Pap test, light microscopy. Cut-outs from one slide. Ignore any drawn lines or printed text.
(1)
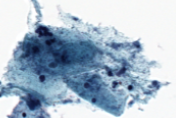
Gardnerella vaginalis (shift in flora suggestive of bacterial vaginosis). Category: organism.
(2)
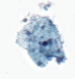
Seen here: Gardnerella vaginalis (shift in flora suggestive of bacterial vaginosis) (category: organism).
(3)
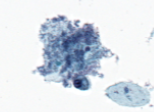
This shows Gardnerella vaginalis (shift in flora suggestive of bacterial vaginosis).
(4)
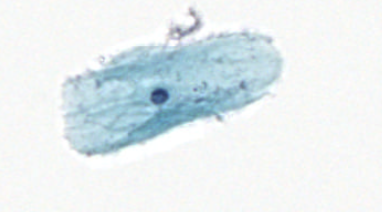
This shows superficial squamous cell(s).
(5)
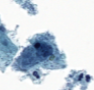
Gardnerella vaginalis (shift in flora suggestive of bacterial vaginosis). Category: organism.